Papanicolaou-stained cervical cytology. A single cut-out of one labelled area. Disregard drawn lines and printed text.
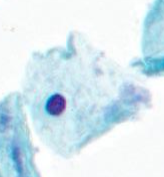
{"finding": "superficial squamous cell(s)", "category": "normal cellular component"}